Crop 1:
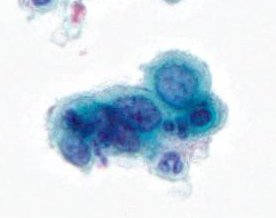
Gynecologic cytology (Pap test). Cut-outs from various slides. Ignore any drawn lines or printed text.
Read as HSIL.
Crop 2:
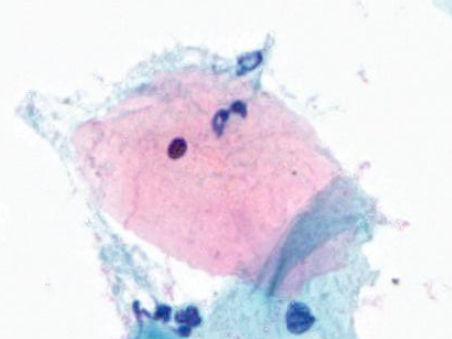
This shows superficial squamous cell(s).
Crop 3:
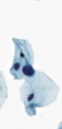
ASC-US.